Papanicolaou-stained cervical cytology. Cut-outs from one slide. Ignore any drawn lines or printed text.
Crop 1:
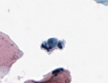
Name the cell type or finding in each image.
Trichomonas vaginalis.
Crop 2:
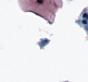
This shows Trichomonas vaginalis.
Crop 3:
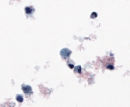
Read as Trichomonas vaginalis.
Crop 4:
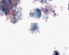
Trichomonas vaginalis.
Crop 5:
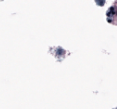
This shows Trichomonas vaginalis.
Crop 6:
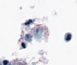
This shows Trichomonas vaginalis.
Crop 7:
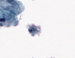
This shows Trichomonas vaginalis.
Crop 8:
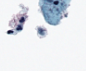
The finding here is Trichomonas vaginalis.